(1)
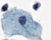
Papanicolaou-stained cervical cytology.
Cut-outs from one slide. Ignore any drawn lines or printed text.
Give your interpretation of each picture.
Seen here: intermediate squamous cell(s) (category: normal cellular component).
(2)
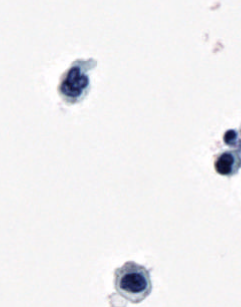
This shows neutrophil(s).
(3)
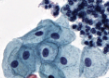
LSIL.
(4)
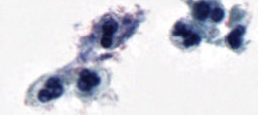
Neutrophil(s).
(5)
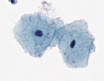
This shows intermediate squamous cell(s).